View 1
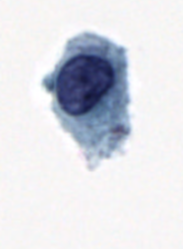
Pap test, light microscopy.
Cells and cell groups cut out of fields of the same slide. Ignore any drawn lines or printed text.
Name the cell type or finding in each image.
HSIL. Category: epithelial cell abnormality, squamous.
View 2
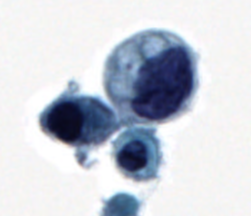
Interpretation: HSIL.